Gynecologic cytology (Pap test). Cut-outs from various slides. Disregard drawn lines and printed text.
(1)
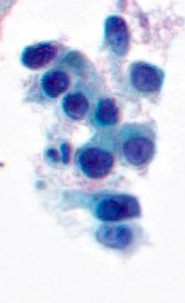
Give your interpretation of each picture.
HSIL.
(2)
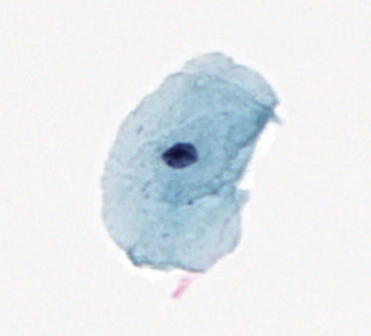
Interpretation: intermediate squamous cell(s).
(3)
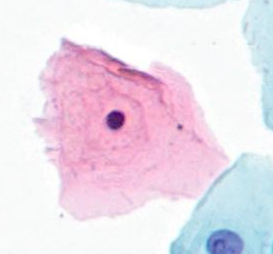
Interpretation: superficial squamous cell(s).
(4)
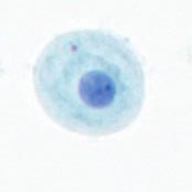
Read as squamous metaplasia.
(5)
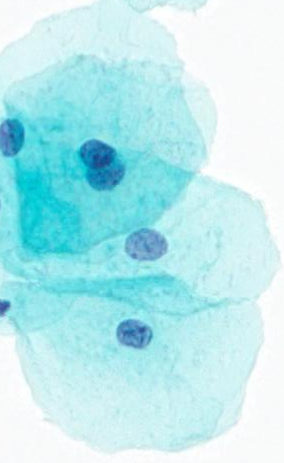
Interpretation: intermediate squamous cell(s).